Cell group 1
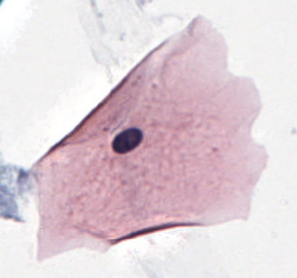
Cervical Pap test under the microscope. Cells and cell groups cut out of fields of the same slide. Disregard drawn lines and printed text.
The finding here is superficial squamous cell(s).
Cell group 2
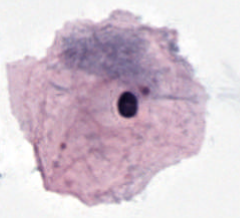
This shows superficial squamous cell(s).